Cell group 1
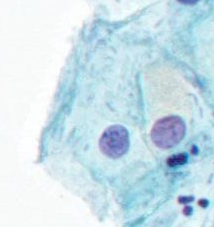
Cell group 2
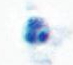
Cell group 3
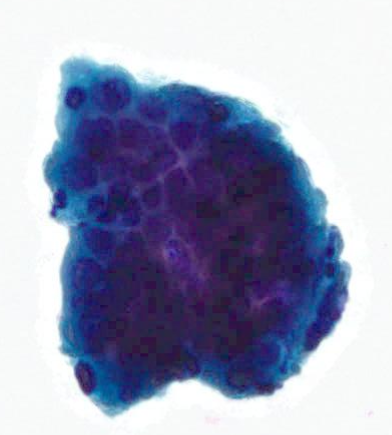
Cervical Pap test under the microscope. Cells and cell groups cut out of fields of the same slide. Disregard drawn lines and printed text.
Cell group 1: intermediate squamous cell(s)
Cell group 2: neutrophil(s)
Cell group 3: adenocarcinoma in situ (AIS)